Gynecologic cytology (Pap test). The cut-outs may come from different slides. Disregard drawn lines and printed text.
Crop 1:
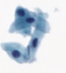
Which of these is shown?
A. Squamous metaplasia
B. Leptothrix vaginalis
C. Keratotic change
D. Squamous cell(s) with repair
A. Squamous metaplasia
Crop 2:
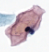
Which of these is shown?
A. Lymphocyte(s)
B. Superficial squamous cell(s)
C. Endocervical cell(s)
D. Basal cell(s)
B. Superficial squamous cell(s)
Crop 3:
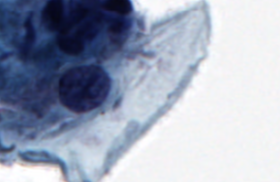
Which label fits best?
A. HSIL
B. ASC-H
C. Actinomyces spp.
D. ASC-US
D. ASC-US